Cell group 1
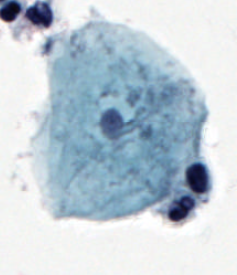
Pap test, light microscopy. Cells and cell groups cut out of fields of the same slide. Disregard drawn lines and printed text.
Intermediate squamous cell(s). Category: normal cellular component.
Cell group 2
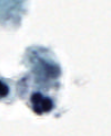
Seen here: Trichomonas vaginalis (category: organism).
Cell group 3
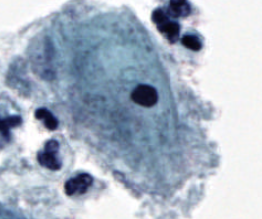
Read as superficial squamous cell(s).
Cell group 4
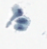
Read as Trichomonas vaginalis.
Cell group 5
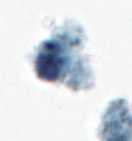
Trichomonas vaginalis. Category: organism.
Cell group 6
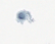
Read as Trichomonas vaginalis.